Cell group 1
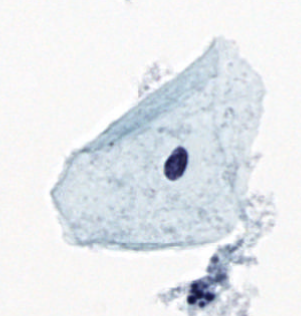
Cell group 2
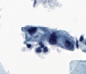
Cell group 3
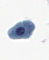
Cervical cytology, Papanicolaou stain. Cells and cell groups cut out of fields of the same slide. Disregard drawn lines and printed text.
Cell group 1: superficial squamous cell(s)
Cell group 2: LSIL
Cell group 3: squamous metaplasia